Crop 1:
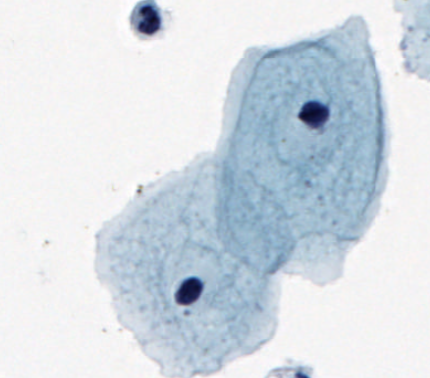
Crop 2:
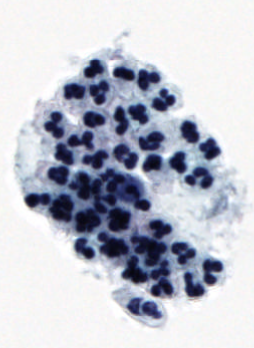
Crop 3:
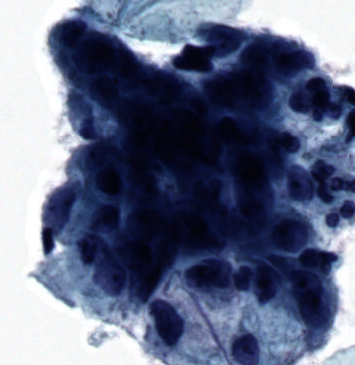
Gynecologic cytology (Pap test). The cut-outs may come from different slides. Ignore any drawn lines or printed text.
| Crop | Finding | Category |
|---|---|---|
| 1 | superficial squamous cell(s) | normal cellular component |
| 2 | neutrophil(s) | - |
| 3 | high-grade squamous intraepithelial lesion (HSIL) | epithelial cell abnormality, squamous |